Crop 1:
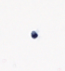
Pap test, light microscopy.
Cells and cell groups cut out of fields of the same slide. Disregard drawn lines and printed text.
The finding here is neutrophil(s).
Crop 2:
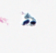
Interpretation: neutrophil(s).
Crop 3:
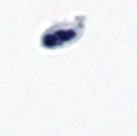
Read as neutrophil(s).